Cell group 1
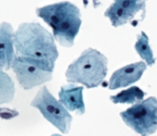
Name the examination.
Papanicolaou-stained cervical cytology.
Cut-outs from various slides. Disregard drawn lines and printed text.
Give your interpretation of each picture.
Seen here: intermediate squamous cell(s) (category: normal cellular component).
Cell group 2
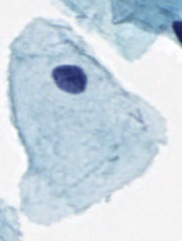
The finding here is intermediate squamous cell(s).
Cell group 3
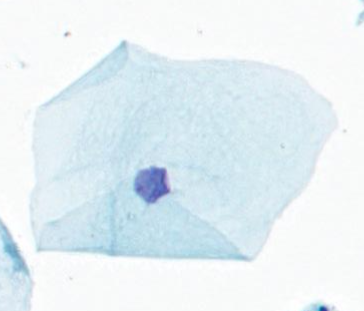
Intermediate squamous cell(s). Category: normal cellular component.
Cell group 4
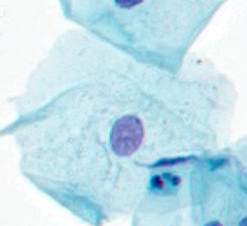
Read as intermediate squamous cell(s).
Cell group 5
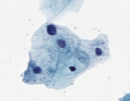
Interpretation: intermediate squamous cell(s).
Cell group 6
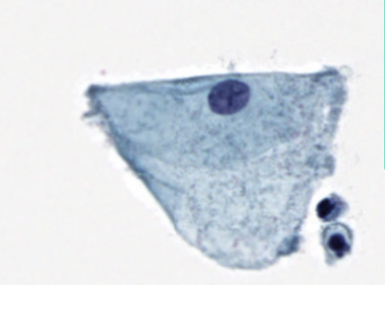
Read as intermediate squamous cell(s).